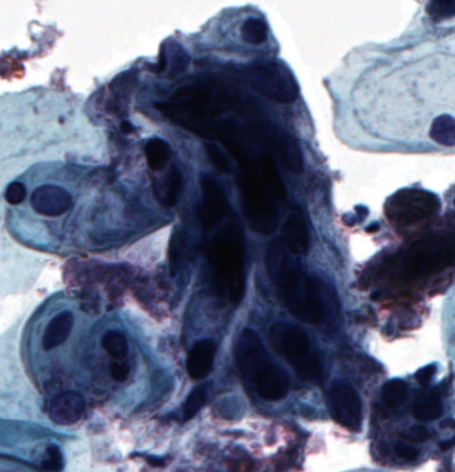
Cervical Pap test under the microscope.
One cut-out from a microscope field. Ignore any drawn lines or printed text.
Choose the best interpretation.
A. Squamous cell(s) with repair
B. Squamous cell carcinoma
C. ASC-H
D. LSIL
C. ASC-H